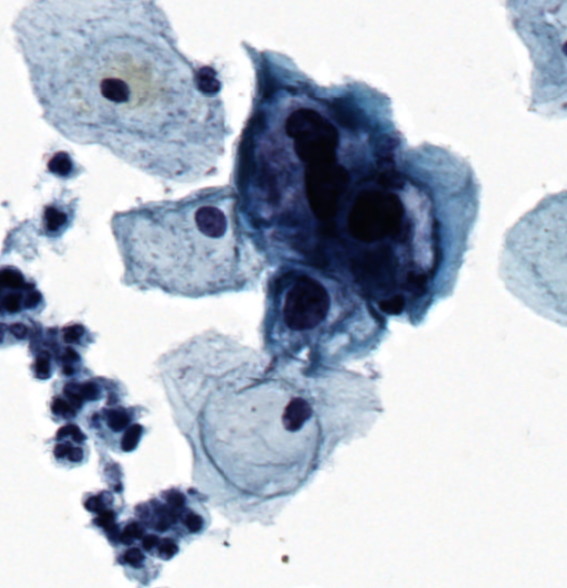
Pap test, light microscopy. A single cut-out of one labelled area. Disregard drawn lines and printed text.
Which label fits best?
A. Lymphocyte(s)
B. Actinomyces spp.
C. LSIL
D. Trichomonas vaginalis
C. LSIL